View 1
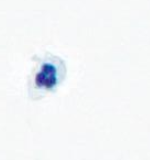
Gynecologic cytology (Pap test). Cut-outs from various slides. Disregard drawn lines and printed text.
This shows polymorphonuclear neutrophil(s).
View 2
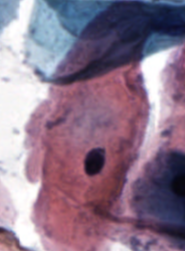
Superficial squamous cell(s). Category: normal cellular component.
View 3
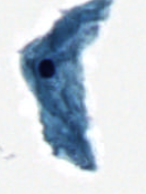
The finding here is superficial squamous cell(s).
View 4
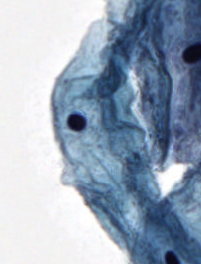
Seen here: superficial squamous cell(s) (category: normal cellular component).
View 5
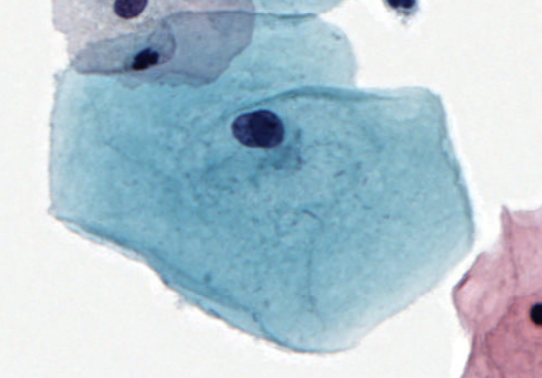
This shows intermediate squamous cell(s).